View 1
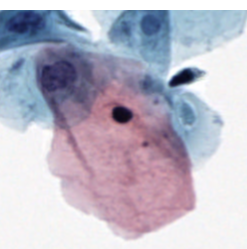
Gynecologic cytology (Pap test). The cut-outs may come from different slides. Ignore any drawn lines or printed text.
Finding: superficial squamous cell(s)
Category: normal cellular component
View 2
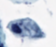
Finding: atypical squamous cells of undetermined significance (ASC-US)
Category: epithelial cell abnormality, squamous
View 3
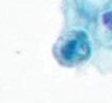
Finding: Trichomonas vaginalis
Category: organism
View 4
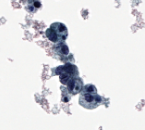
Finding: LSIL
Category: epithelial cell abnormality, squamous
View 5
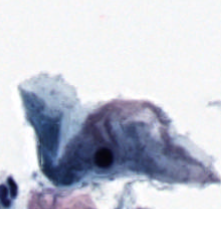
Finding: superficial squamous cell(s)
Category: normal cellular component